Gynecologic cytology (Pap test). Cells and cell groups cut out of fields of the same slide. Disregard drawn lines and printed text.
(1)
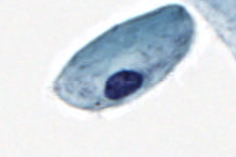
Parabasal cell(s). Category: normal cellular component.
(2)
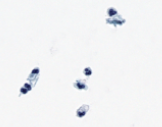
Read as neutrophil(s).
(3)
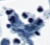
Neutrophil(s).
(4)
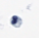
Read as neutrophil(s).
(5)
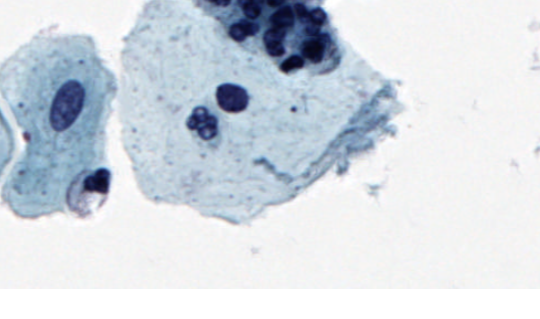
Intermediate squamous cell(s). Category: normal cellular component.
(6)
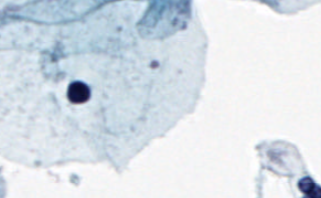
Superficial squamous cell(s).